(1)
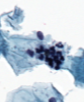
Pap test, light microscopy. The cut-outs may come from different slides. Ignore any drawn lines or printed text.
Interpretation: neutrophil(s).
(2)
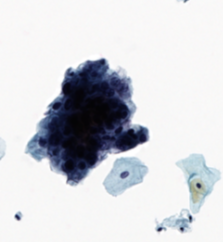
Interpretation: LSIL.
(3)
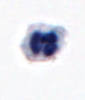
This shows neutrophil(s).